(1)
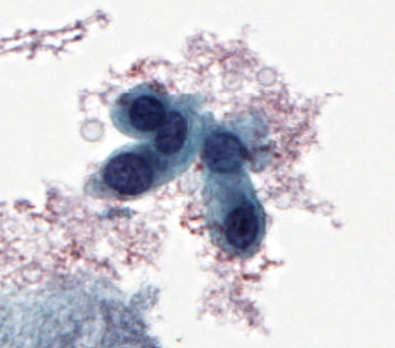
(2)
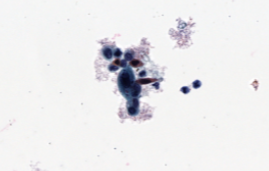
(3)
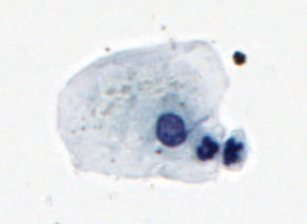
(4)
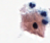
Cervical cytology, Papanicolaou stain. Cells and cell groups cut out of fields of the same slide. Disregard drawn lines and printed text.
Image 1: high-grade squamous intraepithelial lesion (HSIL)
Image 2: squamous cell carcinoma (SCC)
Image 3: intermediate squamous cell(s)
Image 4: keratotic change